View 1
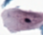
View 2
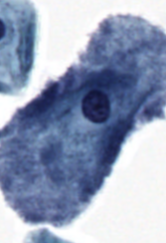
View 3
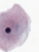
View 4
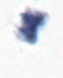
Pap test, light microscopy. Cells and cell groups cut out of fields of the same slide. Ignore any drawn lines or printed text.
View 1: superficial squamous cell(s)
View 2: Gardnerella vaginalis (shift in flora suggestive of bacterial vaginosis)
View 3: superficial squamous cell(s)
View 4: neutrophil(s)